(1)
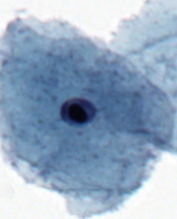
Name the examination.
Pap test, light microscopy.
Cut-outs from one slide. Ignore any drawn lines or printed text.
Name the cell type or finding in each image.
Interpretation: superficial squamous cell(s).
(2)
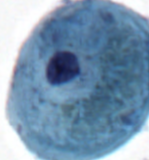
This shows intermediate squamous cell(s).
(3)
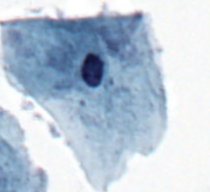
Intermediate squamous cell(s). Category: normal cellular component.
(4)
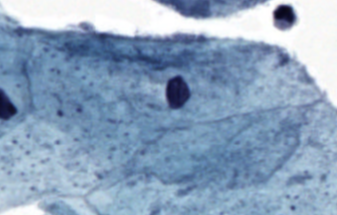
Interpretation: intermediate squamous cell(s).
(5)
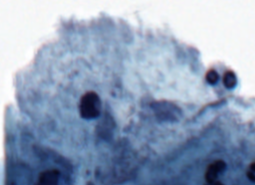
The finding here is superficial squamous cell(s).
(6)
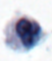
Polymorphonuclear neutrophil(s).